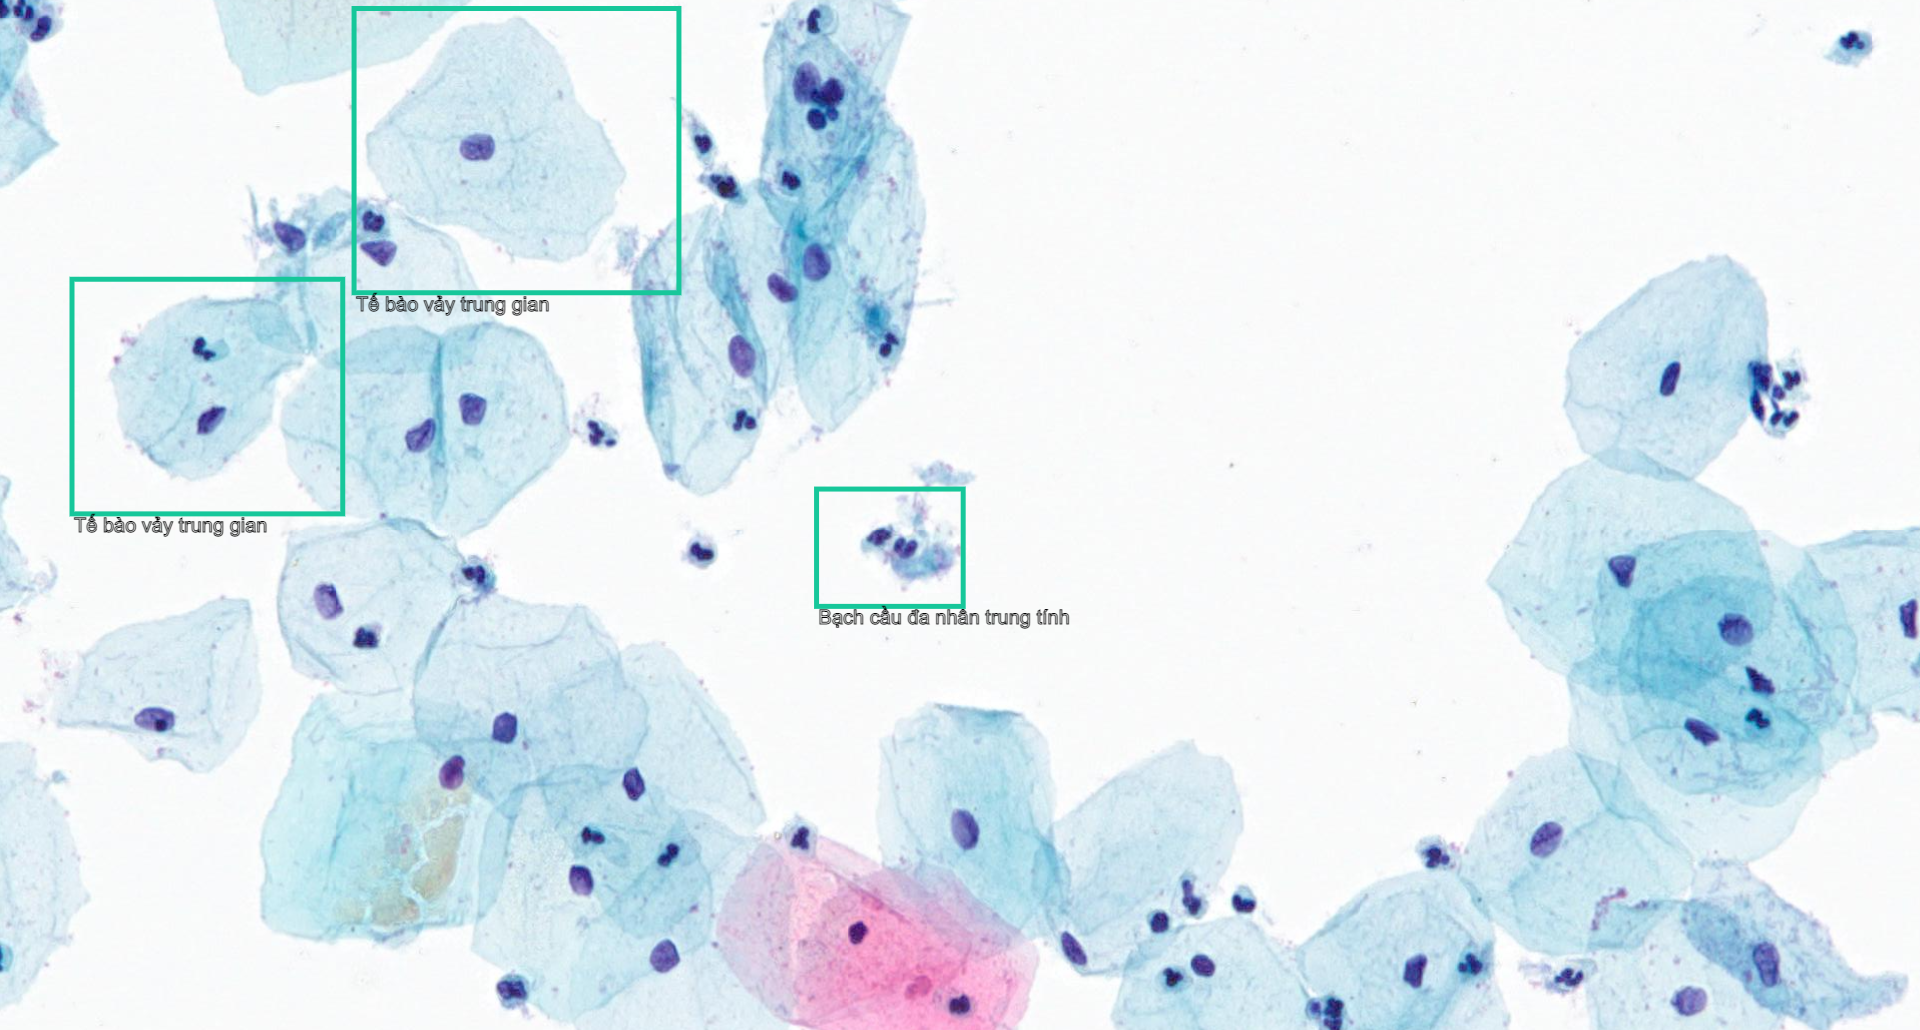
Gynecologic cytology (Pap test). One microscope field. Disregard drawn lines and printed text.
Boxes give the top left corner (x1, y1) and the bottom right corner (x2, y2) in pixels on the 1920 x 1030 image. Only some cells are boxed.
1. Intermediate squamous cell(s): x1=27, y1=561, x2=289, y2=821
2. Intermediate squamous cell(s): x1=72, y1=279, x2=343, y2=514
3. Intermediate squamous cell(s): x1=354, y1=8, x2=679, y2=293
4. Polymorphonuclear neutrophil(s): x1=817, y1=489, x2=963, y2=606
5. Intermediate squamous cell(s): x1=828, y1=681, x2=1119, y2=961